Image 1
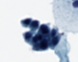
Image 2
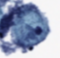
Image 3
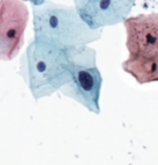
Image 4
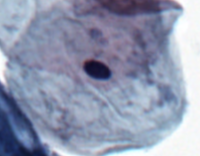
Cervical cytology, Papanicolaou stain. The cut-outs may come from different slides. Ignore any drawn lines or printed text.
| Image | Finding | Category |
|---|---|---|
| 1 | parabasal cell(s) | normal cellular component |
| 2 | shift in flora suggestive of bacterial vaginosis | organism |
| 3 | low-grade squamous intraepithelial lesion (LSIL) | epithelial cell abnormality, squamous |
| 4 | superficial squamous cell(s) | normal cellular component |